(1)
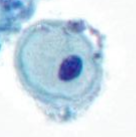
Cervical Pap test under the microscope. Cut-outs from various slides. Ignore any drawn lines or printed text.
Squamous cell(s) with a perinuclear halo.
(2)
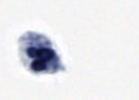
Interpretation: polymorphonuclear neutrophil(s).
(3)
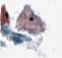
The finding here is superficial squamous cell(s).
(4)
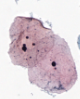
Superficial squamous cell(s).
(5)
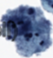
Interpretation: Gardnerella vaginalis (shift in flora suggestive of bacterial vaginosis).